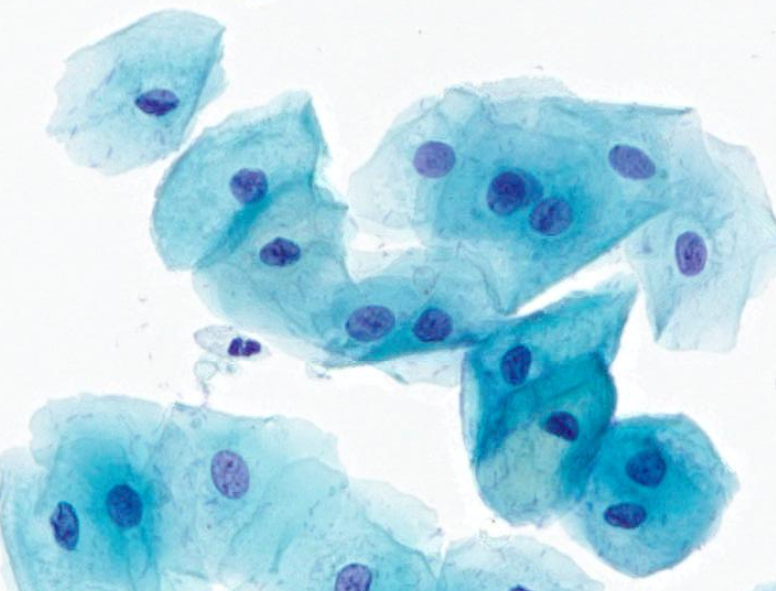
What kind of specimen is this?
Cervical Pap test under the microscope.
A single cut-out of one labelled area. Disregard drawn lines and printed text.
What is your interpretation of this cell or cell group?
Read as intermediate squamous cell(s).